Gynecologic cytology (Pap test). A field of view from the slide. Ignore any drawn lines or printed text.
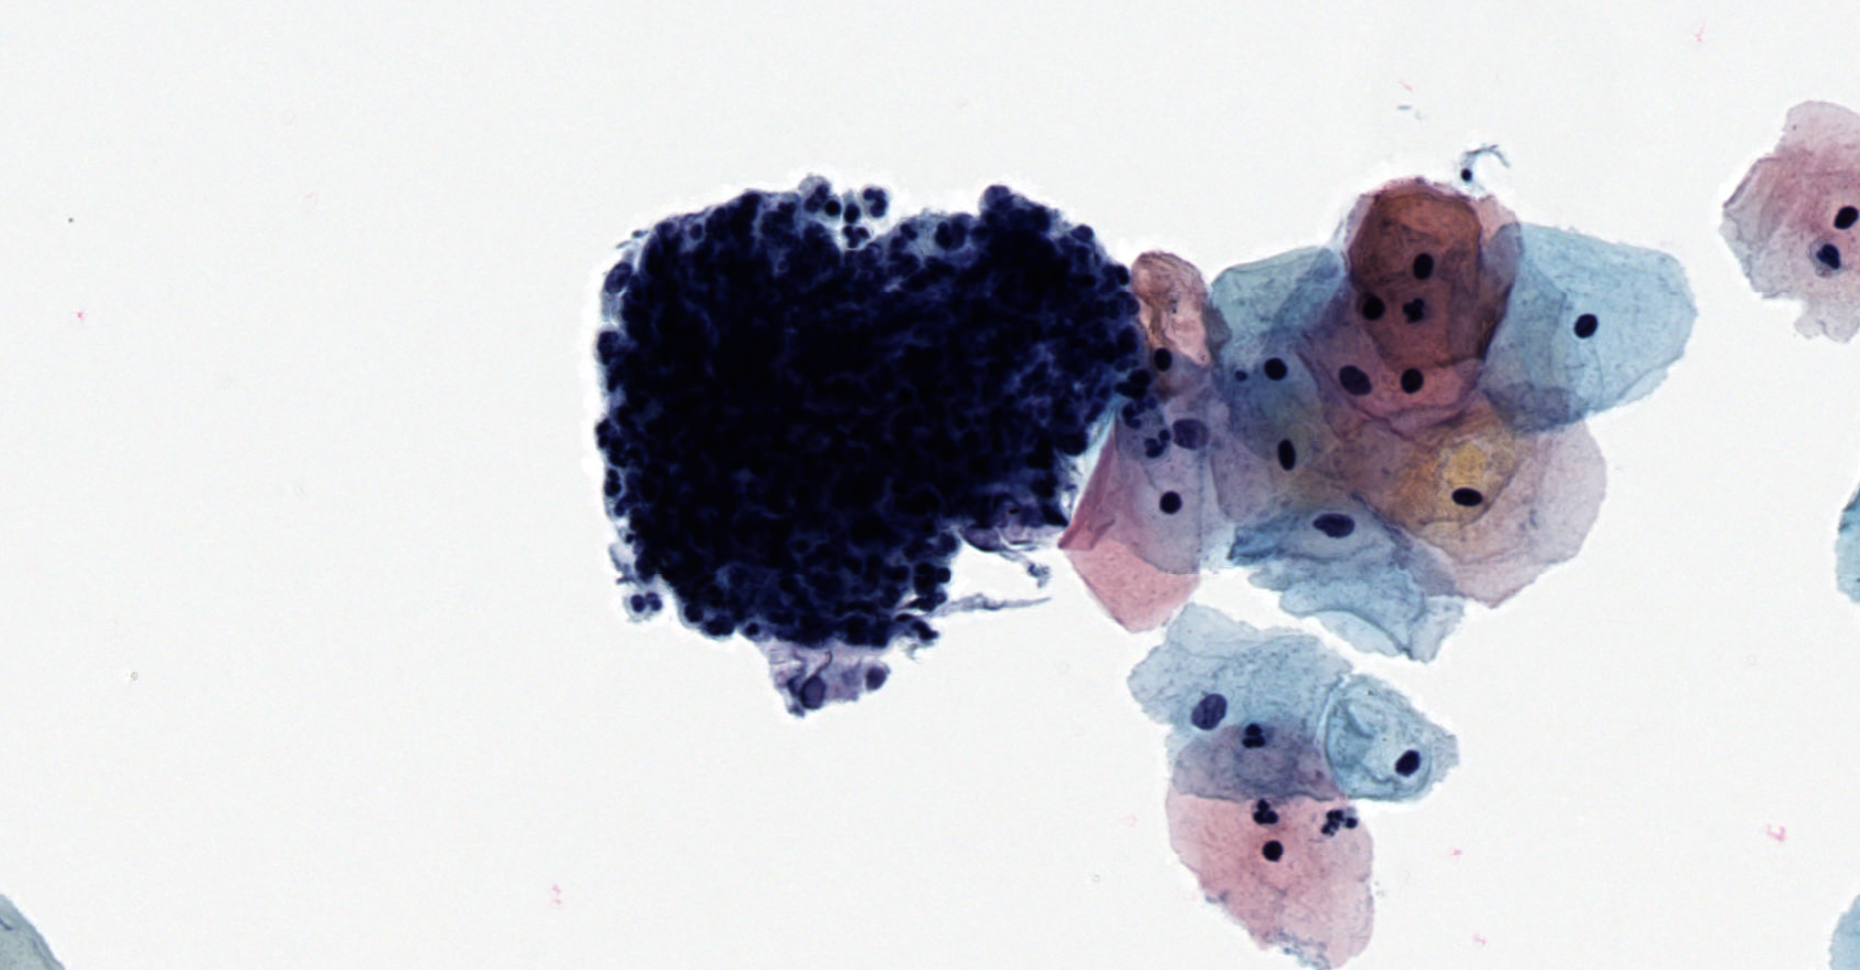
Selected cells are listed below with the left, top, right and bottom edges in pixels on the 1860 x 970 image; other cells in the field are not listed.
1. Superficial squamous cell(s): left=1099, top=683, right=1436, bottom=970
2. Intermediate squamous cell(s): left=1169, top=239, right=1403, bottom=458
3. Intermediate squamous cell(s): left=1206, top=469, right=1508, bottom=657
4. Intermediate squamous cell(s): left=1445, top=193, right=1713, bottom=429
5. Superficial squamous cell(s): left=1681, top=69, right=1860, bottom=388